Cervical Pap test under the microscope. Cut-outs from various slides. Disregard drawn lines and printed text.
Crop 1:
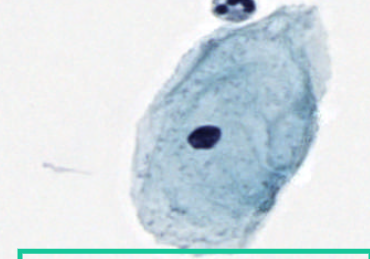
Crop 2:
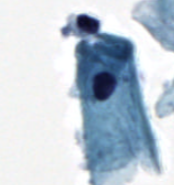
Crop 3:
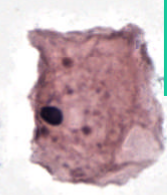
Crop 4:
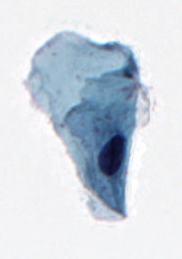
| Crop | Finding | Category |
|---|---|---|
| 1 | superficial squamous cell(s) | normal cellular component |
| 2 | superficial squamous cell(s) | normal cellular component |
| 3 | superficial squamous cell(s) | normal cellular component |
| 4 | intermediate squamous cell(s) | normal cellular component |